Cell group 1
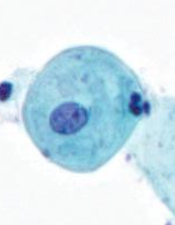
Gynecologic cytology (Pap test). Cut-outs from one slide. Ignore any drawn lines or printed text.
Interpretation: squamous metaplasia.
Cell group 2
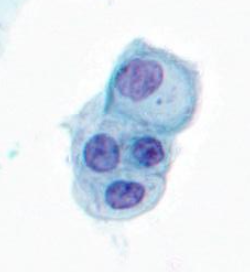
Seen here: high-grade squamous intraepithelial lesion (HSIL) (category: epithelial cell abnormality, squamous).
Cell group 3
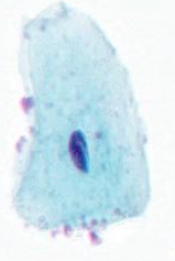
Read as superficial squamous cell(s).
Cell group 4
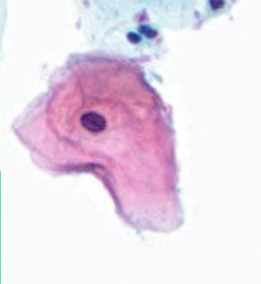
Superficial squamous cell(s).
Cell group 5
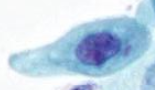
This shows squamous metaplasia.
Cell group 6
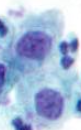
Seen here: atypical squamous cells, cannot exclude HSIL (ASC-H) (category: epithelial cell abnormality, squamous).